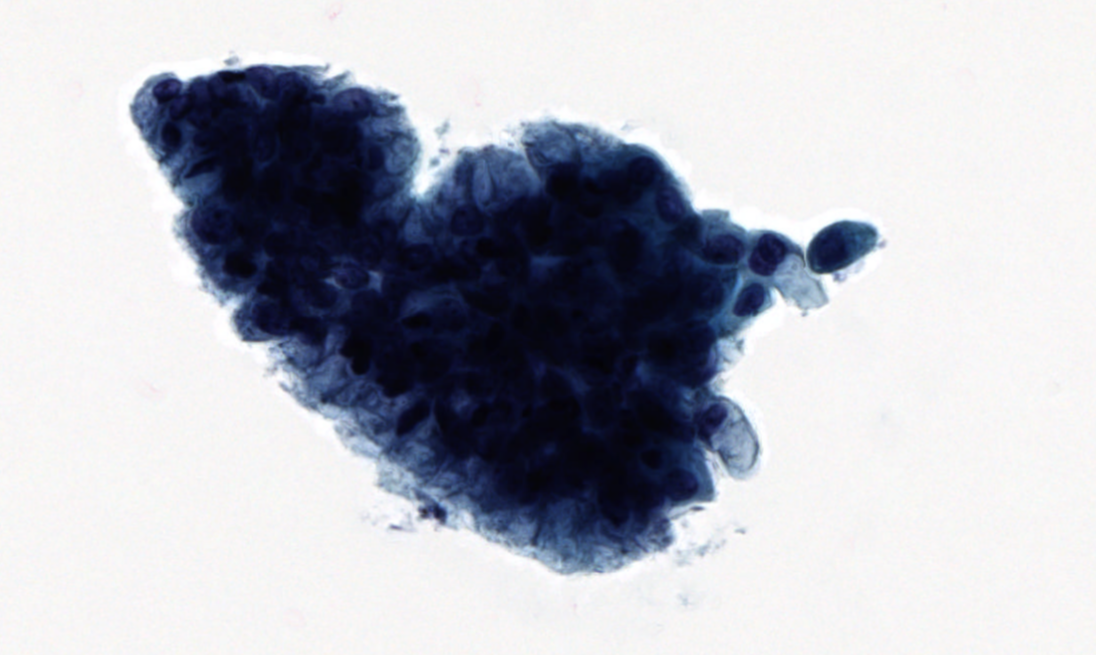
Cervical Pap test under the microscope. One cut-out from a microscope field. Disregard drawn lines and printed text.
Atypical squamous cells, cannot exclude HSIL (ASC-H).